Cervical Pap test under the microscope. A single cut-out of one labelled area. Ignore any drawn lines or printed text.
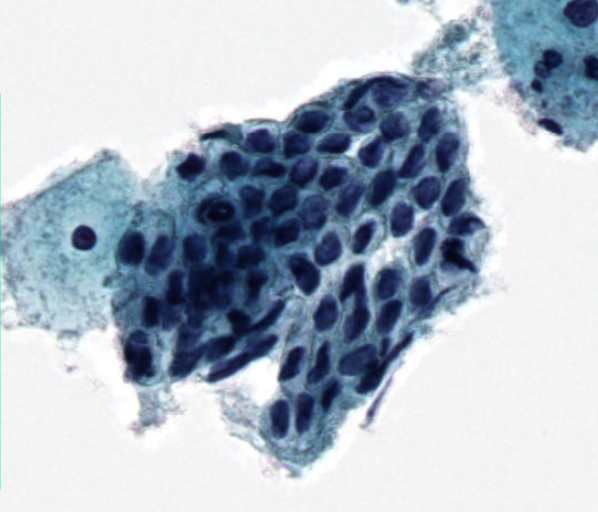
Finding: endocervical glandular cell(s)
Category: normal cellular component